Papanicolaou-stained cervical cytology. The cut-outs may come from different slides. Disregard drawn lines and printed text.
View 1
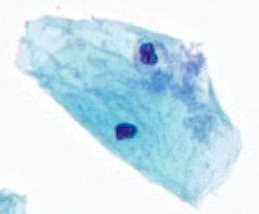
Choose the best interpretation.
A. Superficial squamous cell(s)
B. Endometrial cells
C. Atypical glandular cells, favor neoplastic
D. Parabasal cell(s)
A. Superficial squamous cell(s)
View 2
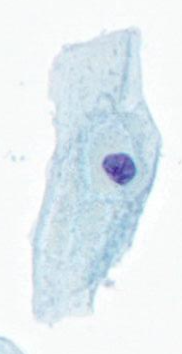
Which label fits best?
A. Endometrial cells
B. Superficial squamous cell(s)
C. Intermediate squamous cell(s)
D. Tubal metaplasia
C. Intermediate squamous cell(s)
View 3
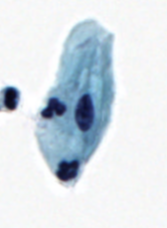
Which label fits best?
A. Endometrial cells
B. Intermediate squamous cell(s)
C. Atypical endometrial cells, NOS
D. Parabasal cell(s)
B. Intermediate squamous cell(s)